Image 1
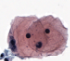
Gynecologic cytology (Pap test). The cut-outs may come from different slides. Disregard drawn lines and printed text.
Read as superficial squamous cell(s).
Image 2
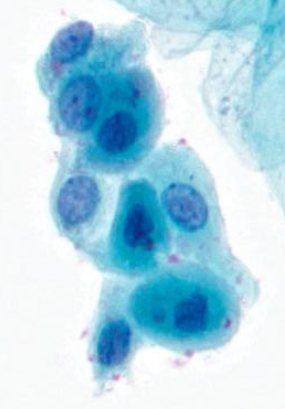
This shows squamous metaplasia.
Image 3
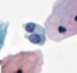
Endocervical glandular cell(s). Category: normal cellular component.
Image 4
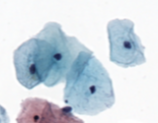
This shows superficial squamous cell(s).
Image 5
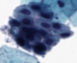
Squamous metaplasia.